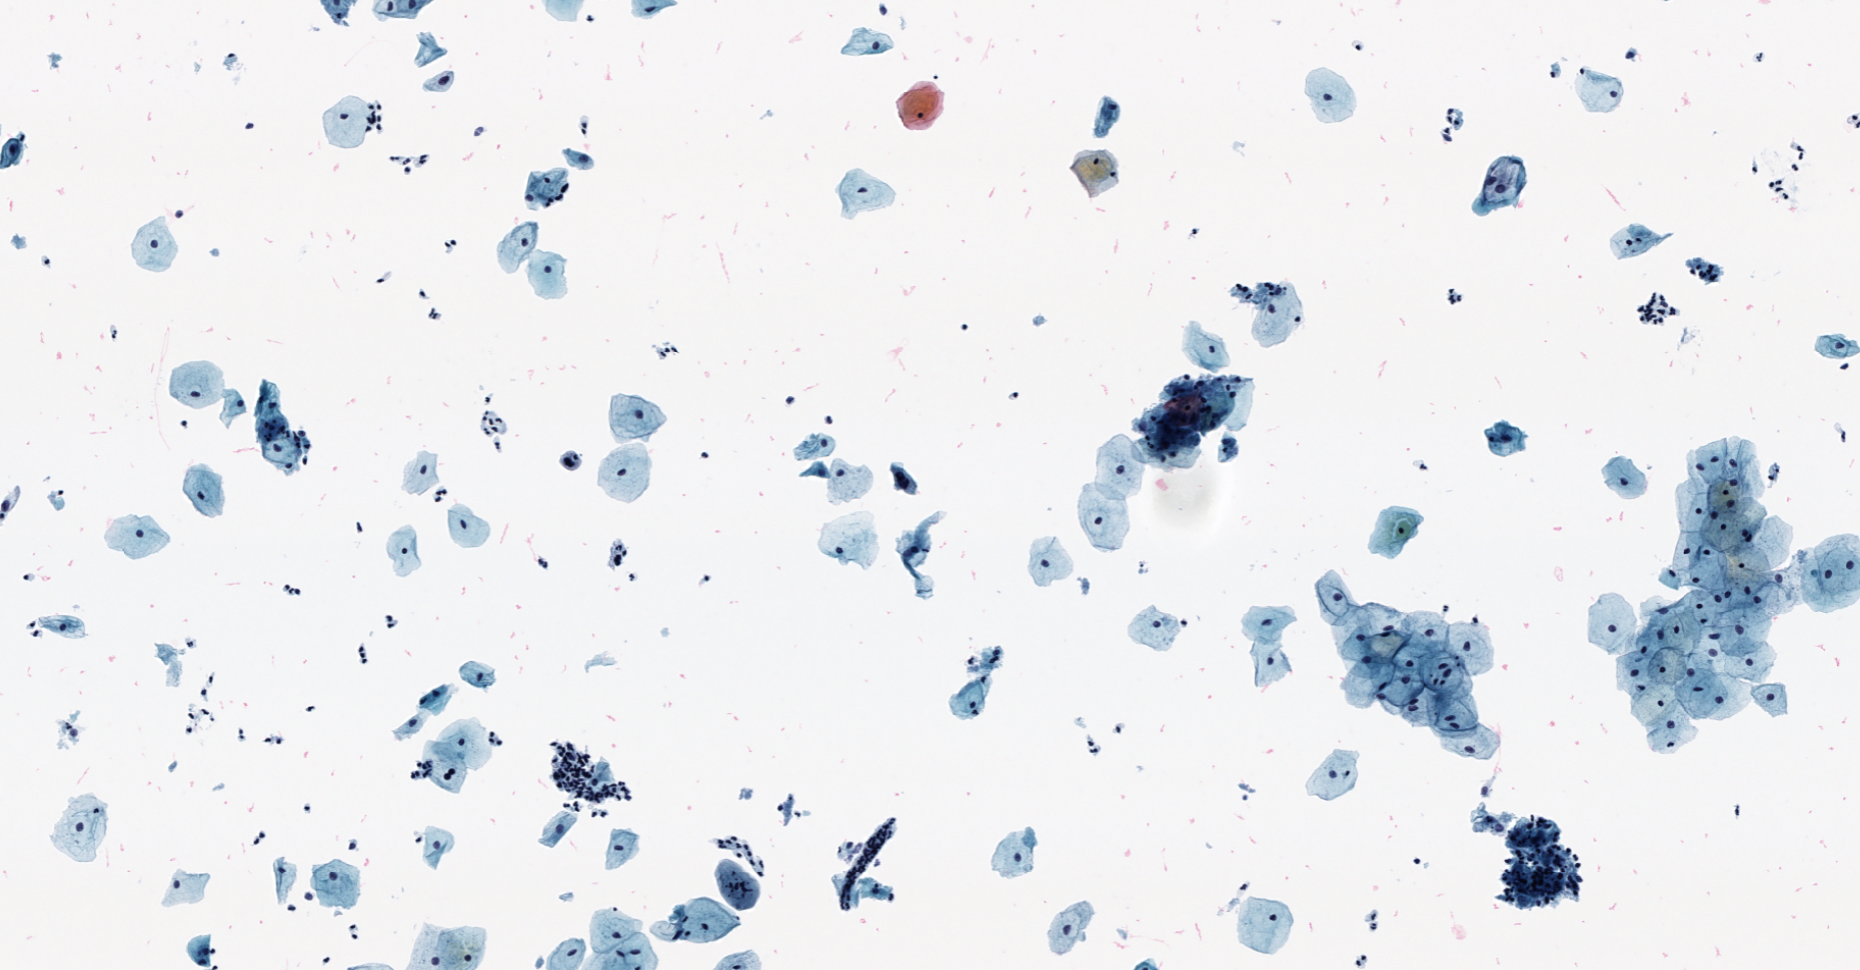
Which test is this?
Cervical cytology, Papanicolaou stain.
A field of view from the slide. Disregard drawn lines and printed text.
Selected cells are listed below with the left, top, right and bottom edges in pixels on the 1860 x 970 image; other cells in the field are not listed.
1. ASC-H: left=539, top=439, right=601, bottom=490
2. HSIL: left=865, top=445, right=970, bottom=530
3. ASC-US: left=1465, top=144, right=1540, bottom=243